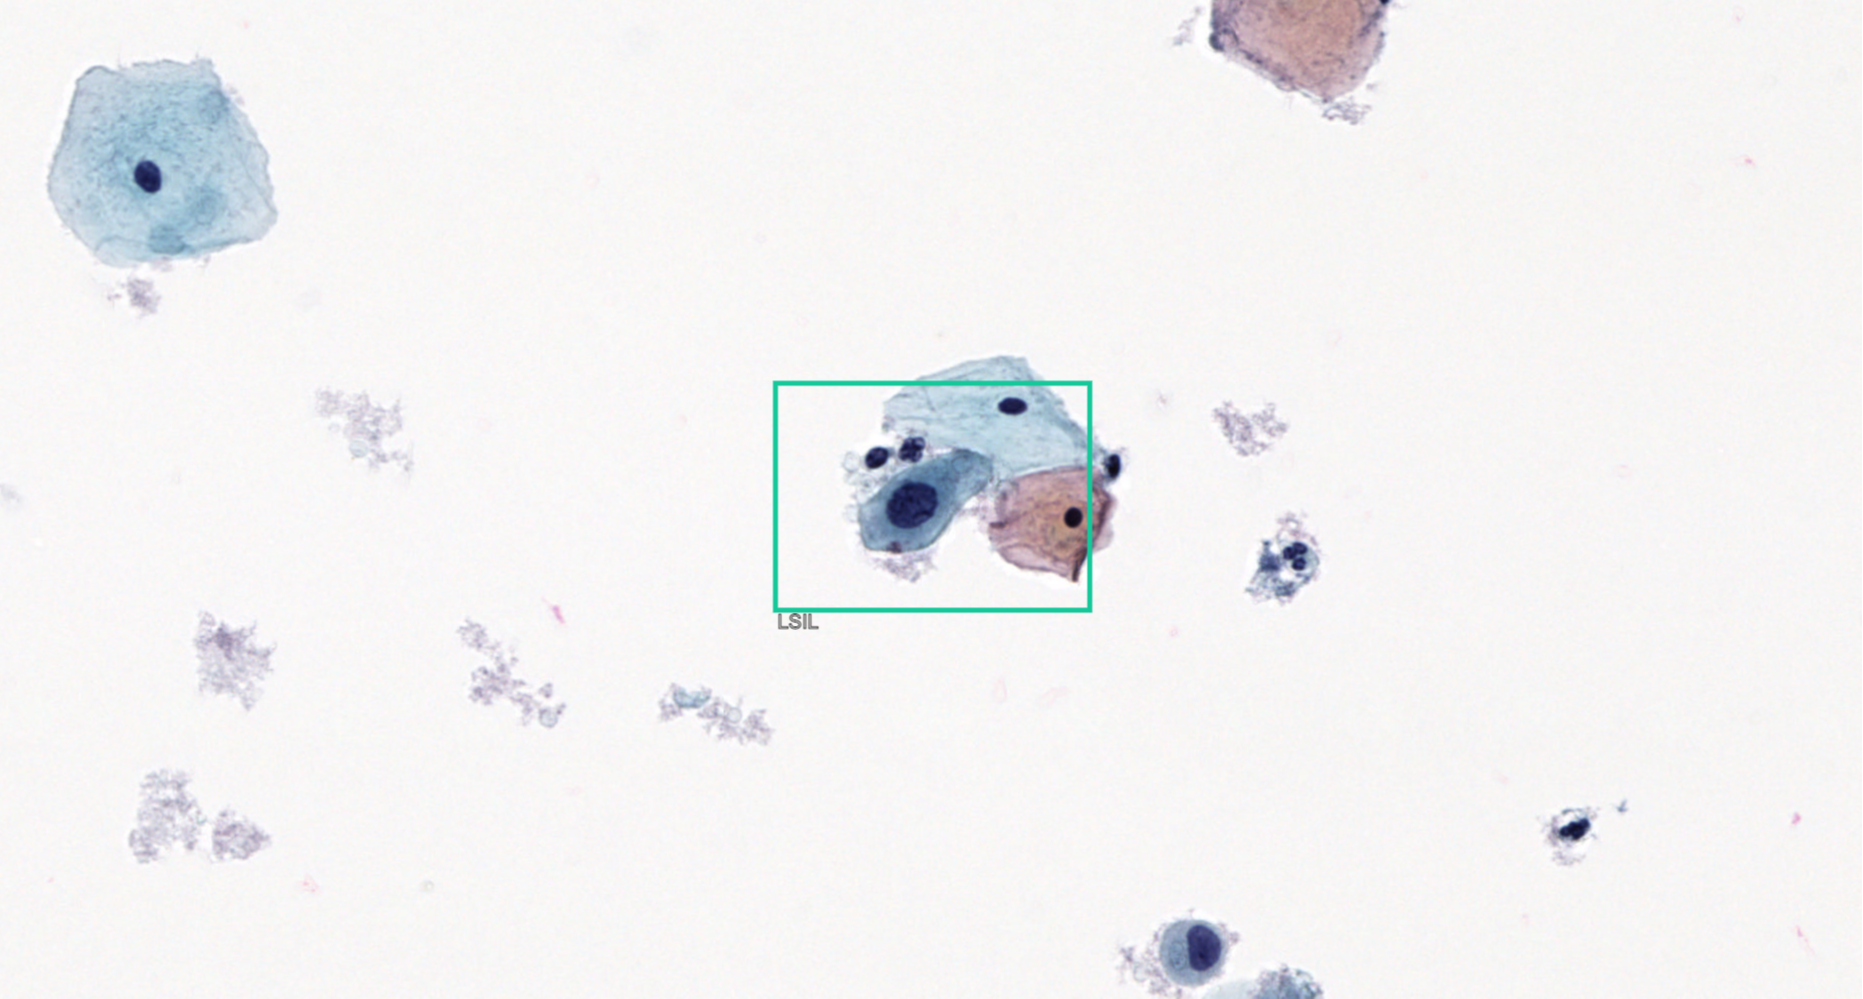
Gynecologic cytology (Pap test).
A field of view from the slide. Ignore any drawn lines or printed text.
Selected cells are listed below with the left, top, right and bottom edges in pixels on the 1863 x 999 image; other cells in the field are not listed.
- left=1, top=15, right=394, bottom=293: intermediate squamous cell(s)
- left=776, top=384, right=1090, bottom=611: low-grade squamous intraepithelial lesion (LSIL)
- left=1157, top=478, right=1449, bottom=661: polymorphonuclear neutrophil(s)